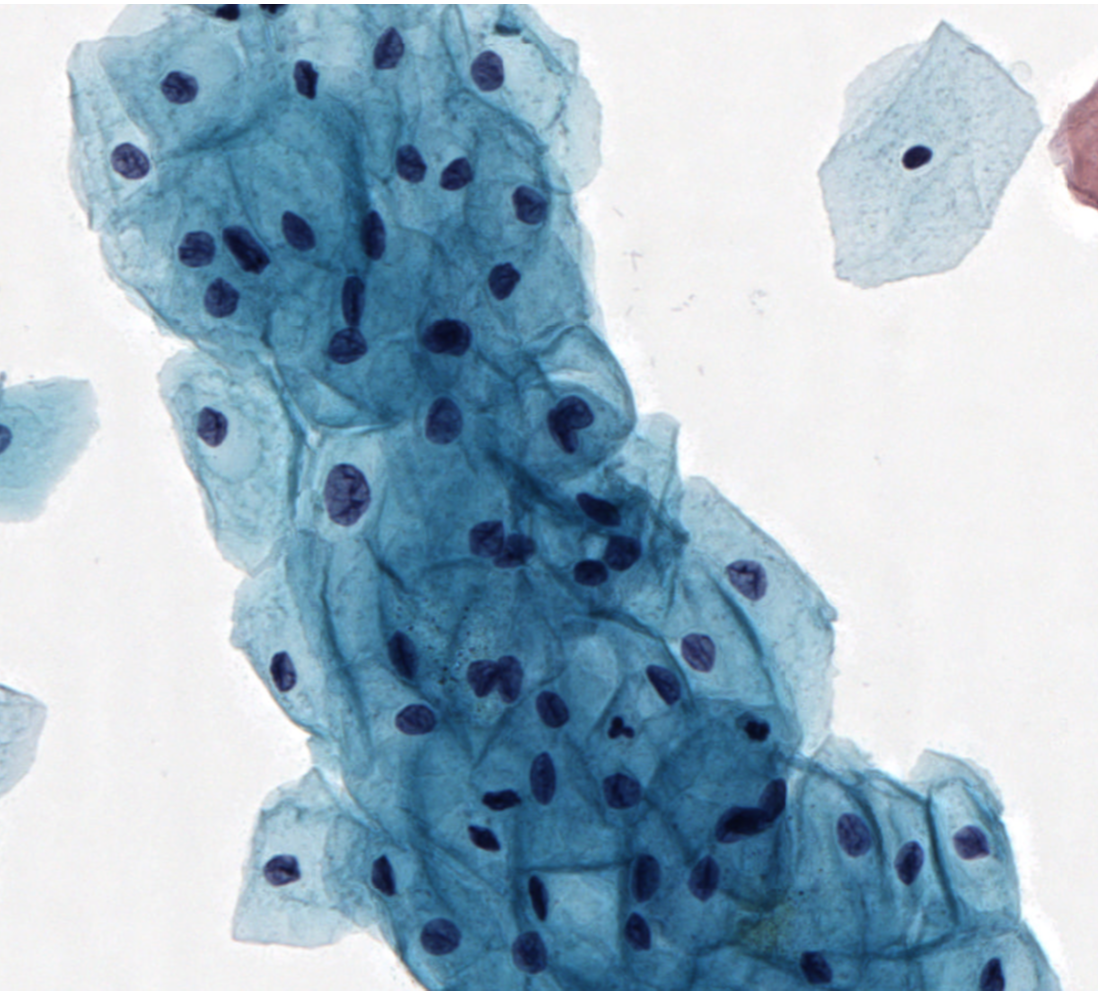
Cervical Pap test under the microscope.
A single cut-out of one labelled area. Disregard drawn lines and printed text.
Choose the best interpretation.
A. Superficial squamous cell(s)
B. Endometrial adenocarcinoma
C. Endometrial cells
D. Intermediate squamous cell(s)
D. Intermediate squamous cell(s)